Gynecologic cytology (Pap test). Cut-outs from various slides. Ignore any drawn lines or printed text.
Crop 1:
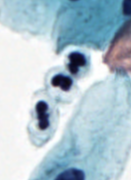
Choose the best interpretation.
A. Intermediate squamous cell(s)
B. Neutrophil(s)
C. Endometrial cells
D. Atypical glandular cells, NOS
B. Neutrophil(s)
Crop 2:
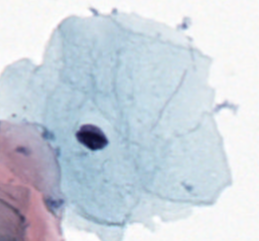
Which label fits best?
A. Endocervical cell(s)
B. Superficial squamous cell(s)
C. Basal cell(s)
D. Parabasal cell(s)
B. Superficial squamous cell(s)